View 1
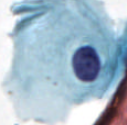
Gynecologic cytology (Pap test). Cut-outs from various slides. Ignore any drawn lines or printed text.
Interpretation: intermediate squamous cell(s).
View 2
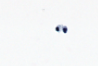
Neutrophil(s).
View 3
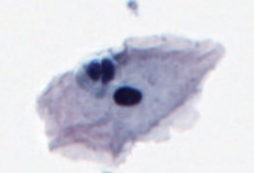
Read as superficial squamous cell(s).
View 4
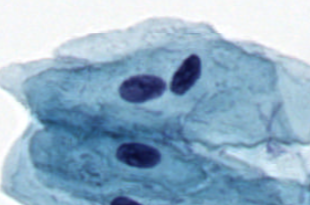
This shows intermediate squamous cell(s).
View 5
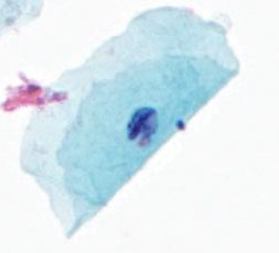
Seen here: intermediate squamous cell(s) (category: normal cellular component).